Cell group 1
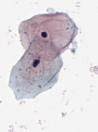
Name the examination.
Cervical cytology, Papanicolaou stain.
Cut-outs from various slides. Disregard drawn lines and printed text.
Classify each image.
The finding here is superficial squamous cell(s).
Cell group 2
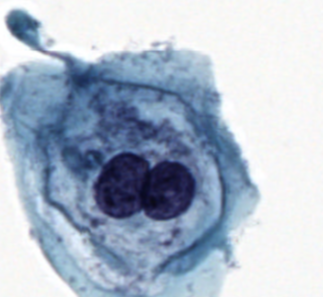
Read as LSIL.
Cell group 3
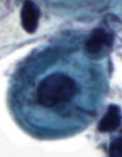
This shows squamous metaplasia.